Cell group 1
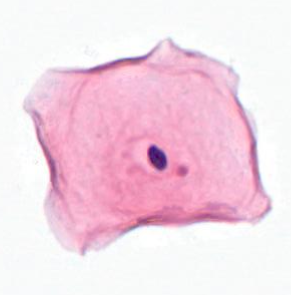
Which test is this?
Pap test, light microscopy.
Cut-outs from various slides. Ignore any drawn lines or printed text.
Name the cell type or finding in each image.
Seen here: superficial squamous cell(s) (category: normal cellular component).
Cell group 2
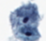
The finding here is Gardnerella vaginalis (shift in flora suggestive of bacterial vaginosis).
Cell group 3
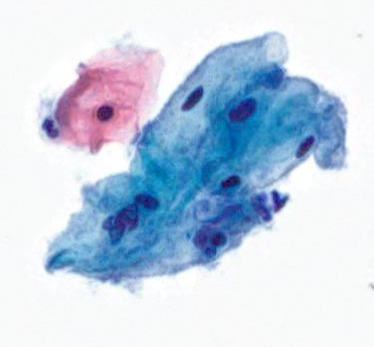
Read as superficial squamous cell(s).
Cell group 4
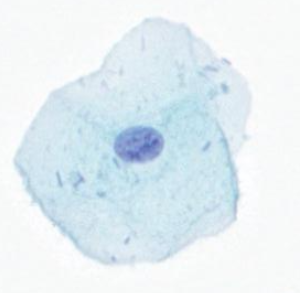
Interpretation: intermediate squamous cell(s).